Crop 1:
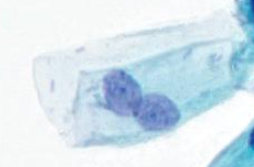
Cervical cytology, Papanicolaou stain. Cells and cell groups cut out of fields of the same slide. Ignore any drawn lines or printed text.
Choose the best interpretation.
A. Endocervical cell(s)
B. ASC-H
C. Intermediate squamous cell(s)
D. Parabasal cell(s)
C. Intermediate squamous cell(s)
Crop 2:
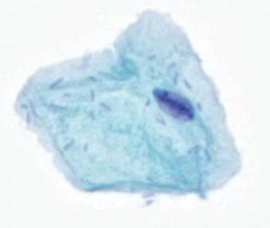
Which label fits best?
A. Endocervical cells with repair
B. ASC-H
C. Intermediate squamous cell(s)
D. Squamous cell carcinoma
C. Intermediate squamous cell(s)
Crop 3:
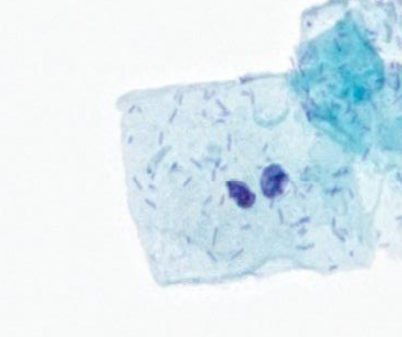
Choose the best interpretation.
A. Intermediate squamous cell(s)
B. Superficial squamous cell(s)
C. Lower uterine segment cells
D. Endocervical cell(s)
A. Intermediate squamous cell(s)